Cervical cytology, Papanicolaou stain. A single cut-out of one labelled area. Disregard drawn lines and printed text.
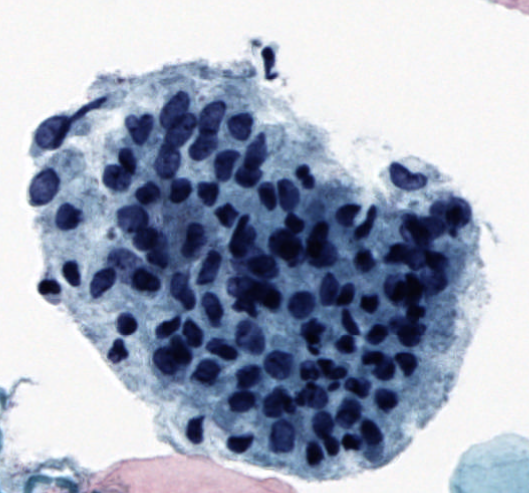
Interpretation: endocervical glandular cell(s).